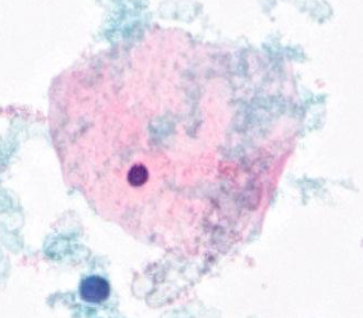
Papanicolaou-stained cervical cytology.
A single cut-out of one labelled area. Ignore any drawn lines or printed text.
Read as superficial squamous cell(s).